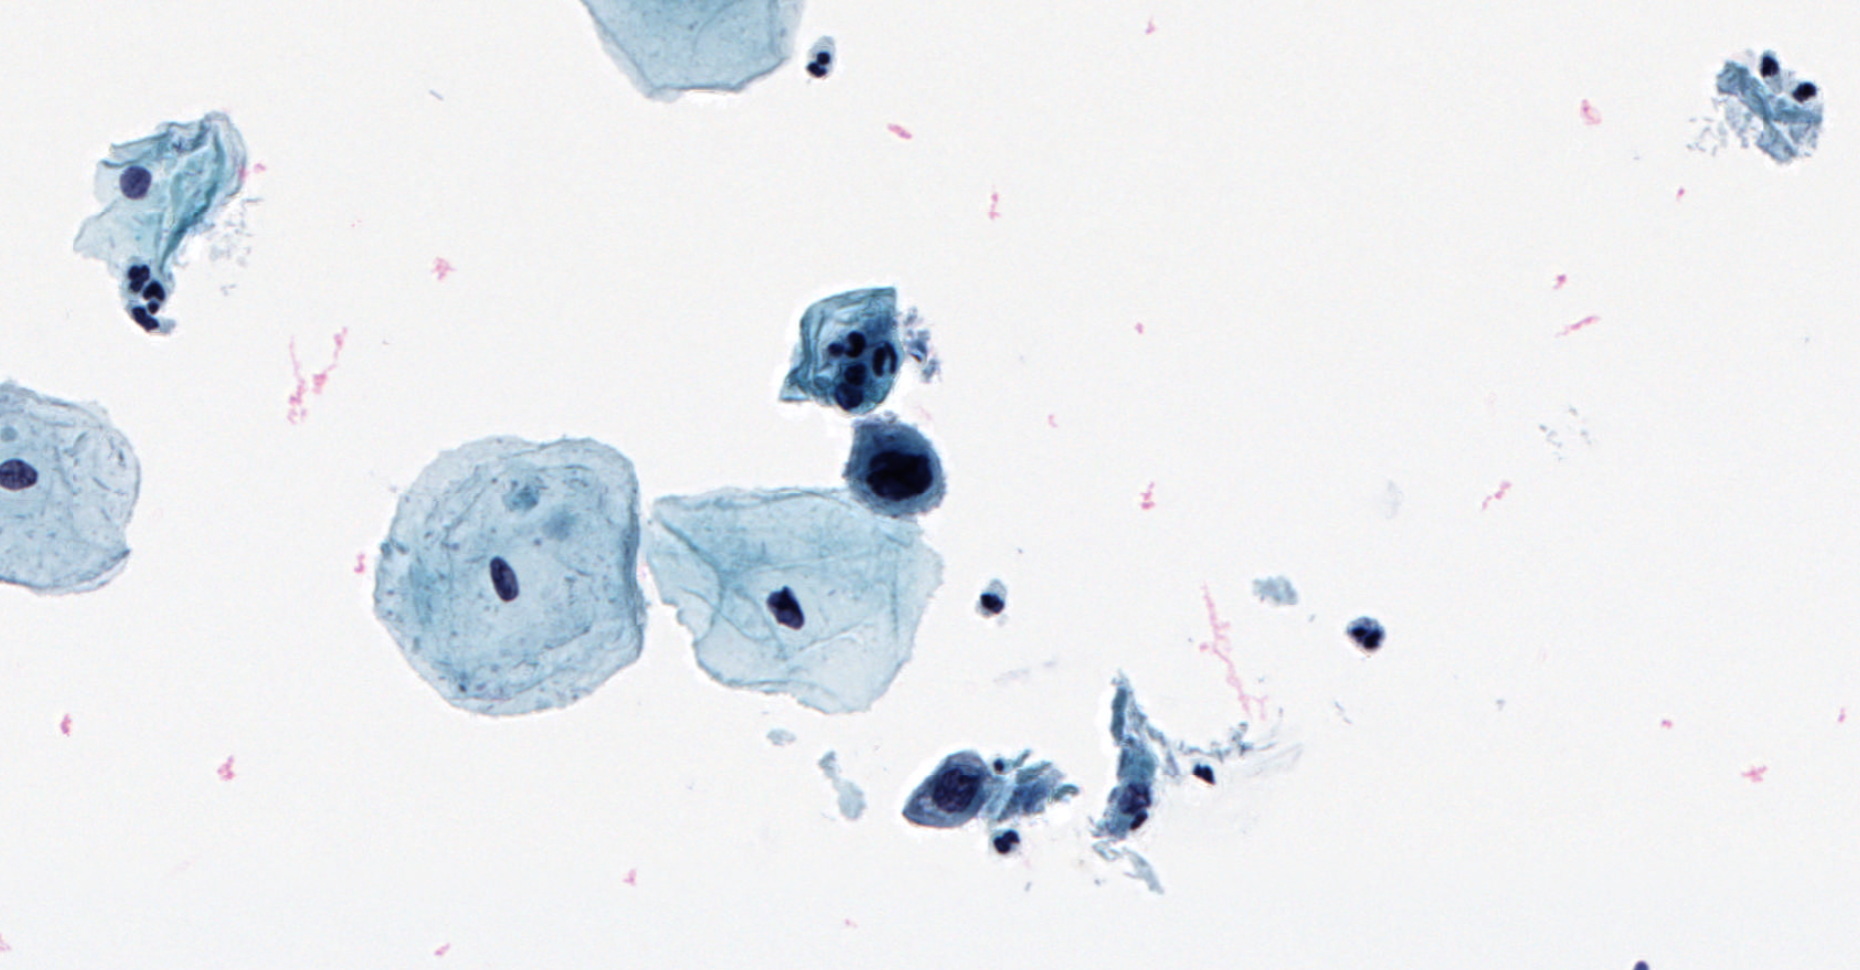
Cervical Pap test under the microscope.
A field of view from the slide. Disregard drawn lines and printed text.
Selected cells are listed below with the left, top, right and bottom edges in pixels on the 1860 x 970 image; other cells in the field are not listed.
- left=288, top=418, right=645, bottom=731: intermediate squamous cell(s)
- left=784, top=381, right=970, bottom=567: atypical squamous cells, cannot exclude HSIL (ASC-H)
- left=863, top=696, right=1042, bottom=880: atypical squamous cells, cannot exclude HSIL (ASC-H)